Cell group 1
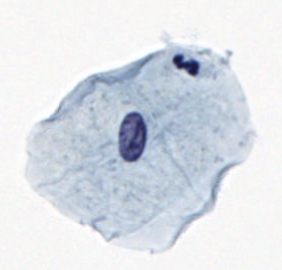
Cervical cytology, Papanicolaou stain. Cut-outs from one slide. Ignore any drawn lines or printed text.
This shows intermediate squamous cell(s).
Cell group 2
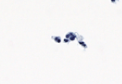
Read as polymorphonuclear neutrophil(s).
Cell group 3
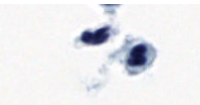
This shows polymorphonuclear neutrophil(s).
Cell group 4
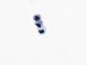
Polymorphonuclear neutrophil(s).
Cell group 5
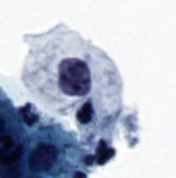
The finding here is intermediate squamous cell(s).
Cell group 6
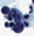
Read as high-grade squamous intraepithelial lesion (HSIL).